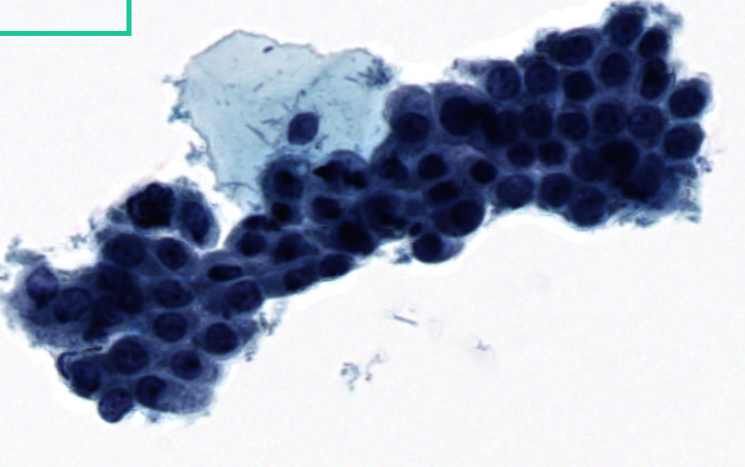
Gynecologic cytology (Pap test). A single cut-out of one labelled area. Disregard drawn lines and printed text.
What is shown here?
Seen here: endocervical glandular cell(s) (category: normal cellular component).